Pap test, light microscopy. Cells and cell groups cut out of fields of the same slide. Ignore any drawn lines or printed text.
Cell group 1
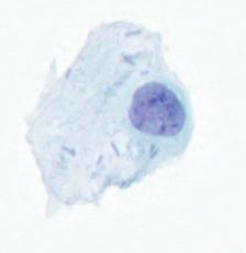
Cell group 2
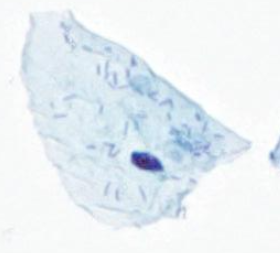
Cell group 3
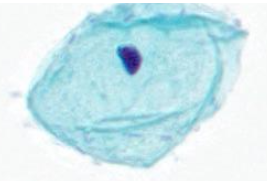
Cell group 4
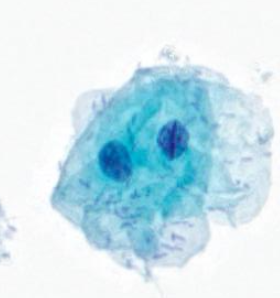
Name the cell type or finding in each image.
Cell group 1: atypical squamous cells of undetermined significance (ASC-US)
Cell group 2: superficial squamous cell(s)
Cell group 3: intermediate squamous cell(s)
Cell group 4: intermediate squamous cell(s)